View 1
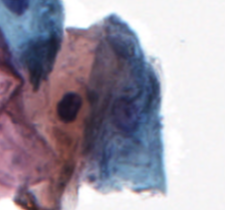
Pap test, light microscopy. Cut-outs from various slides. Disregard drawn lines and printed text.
Interpretation: superficial squamous cell(s).
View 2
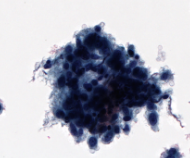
The finding here is squamous cell carcinoma.
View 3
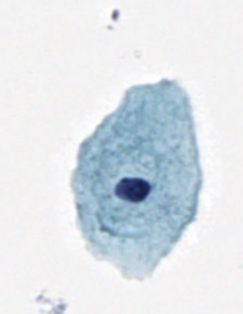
Intermediate squamous cell(s). Category: normal cellular component.
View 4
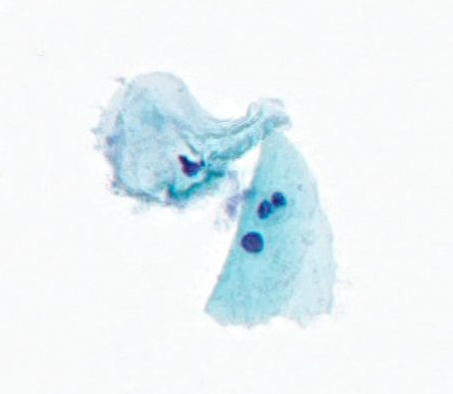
Superficial squamous cell(s). Category: normal cellular component.